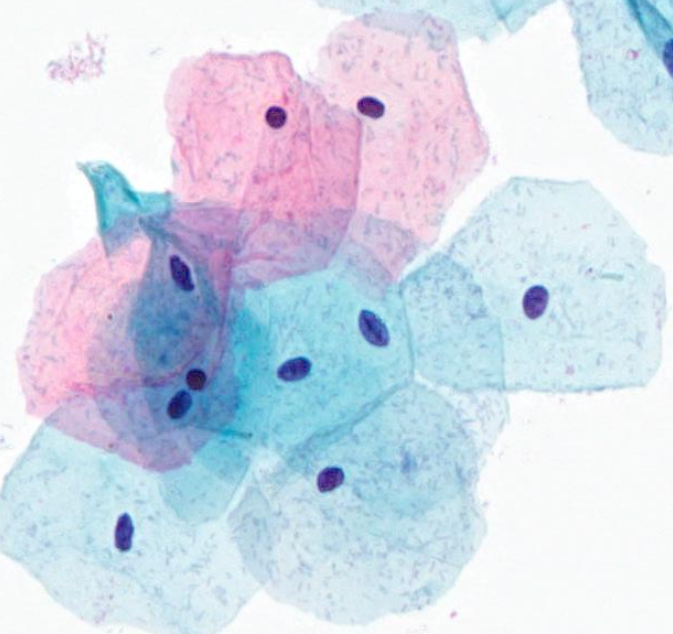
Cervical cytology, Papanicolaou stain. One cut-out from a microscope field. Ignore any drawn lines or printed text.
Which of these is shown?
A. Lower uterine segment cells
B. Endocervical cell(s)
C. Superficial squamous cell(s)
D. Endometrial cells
C. Superficial squamous cell(s)